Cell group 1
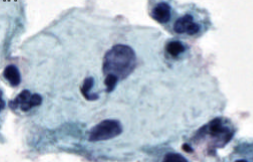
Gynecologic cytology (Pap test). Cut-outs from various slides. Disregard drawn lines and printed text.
Seen here: intermediate squamous cell(s) (category: normal cellular component).
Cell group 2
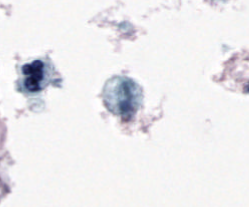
Seen here: Trichomonas vaginalis (category: organism).
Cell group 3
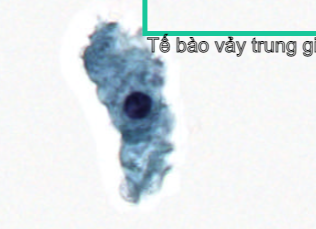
This shows intermediate squamous cell(s).